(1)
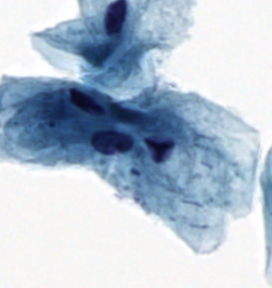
Cervical cytology, Papanicolaou stain.
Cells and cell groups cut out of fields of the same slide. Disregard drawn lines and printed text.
Finding: intermediate squamous cell(s)
Category: normal cellular component
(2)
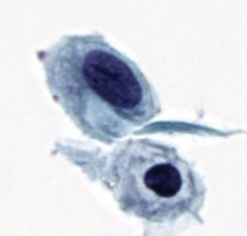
Finding: ASC-H
Category: epithelial cell abnormality, squamous
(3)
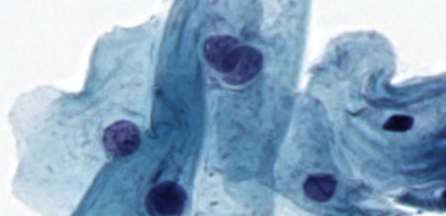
Finding: intermediate squamous cell(s)
Category: normal cellular component
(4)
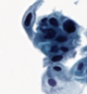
Finding: ASC-H
Category: epithelial cell abnormality, squamous
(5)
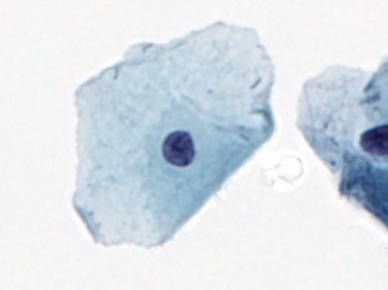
Finding: intermediate squamous cell(s)
Category: normal cellular component
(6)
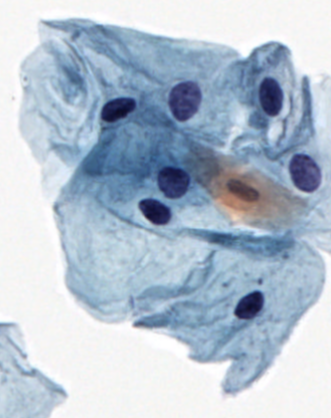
Finding: intermediate squamous cell(s)
Category: normal cellular component
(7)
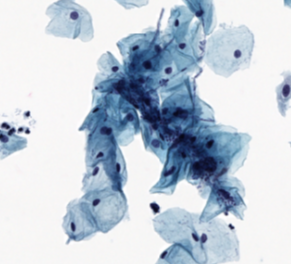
Finding: fungal organisms morphologically consistent with Candida spp.
Category: organism
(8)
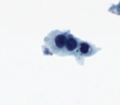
Finding: ASC-H
Category: epithelial cell abnormality, squamous